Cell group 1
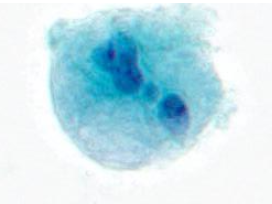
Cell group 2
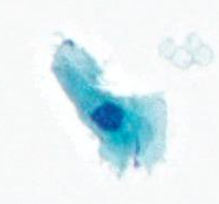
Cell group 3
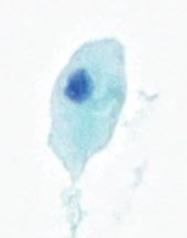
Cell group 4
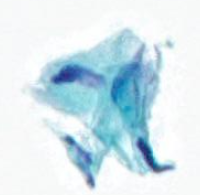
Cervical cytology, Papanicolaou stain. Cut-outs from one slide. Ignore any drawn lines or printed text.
Cell group 1: squamous metaplasia
Cell group 2: intermediate squamous cell(s)
Cell group 3: squamous metaplasia
Cell group 4: squamous metaplasia